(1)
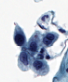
Gynecologic cytology (Pap test).
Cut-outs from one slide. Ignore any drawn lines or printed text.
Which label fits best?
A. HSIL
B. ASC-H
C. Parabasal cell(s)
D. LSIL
A. HSIL
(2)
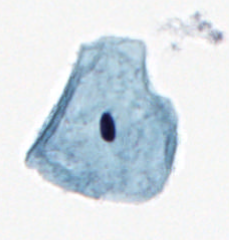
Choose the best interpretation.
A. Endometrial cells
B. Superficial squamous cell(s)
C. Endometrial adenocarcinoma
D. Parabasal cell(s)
B. Superficial squamous cell(s)